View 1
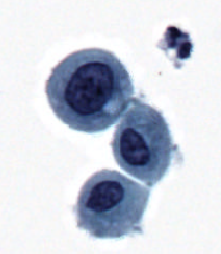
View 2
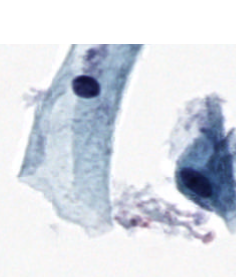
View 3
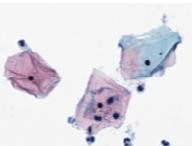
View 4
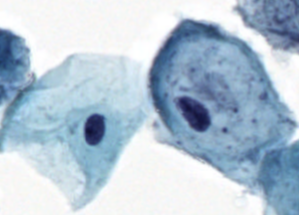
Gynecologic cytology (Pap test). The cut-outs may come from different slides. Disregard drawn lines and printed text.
View 1: HSIL
View 2: intermediate squamous cell(s)
View 3: superficial squamous cell(s)
View 4: intermediate squamous cell(s)